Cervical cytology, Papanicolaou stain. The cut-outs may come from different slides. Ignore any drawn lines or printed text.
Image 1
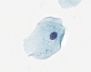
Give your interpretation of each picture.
The finding here is intermediate squamous cell(s).
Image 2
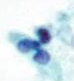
The finding here is polymorphonuclear neutrophil(s).
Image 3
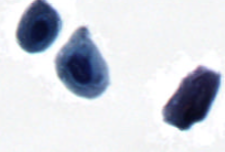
The finding here is squamous metaplasia.
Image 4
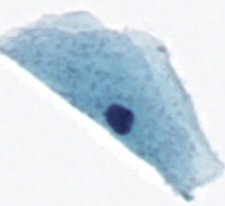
The finding here is superficial squamous cell(s).
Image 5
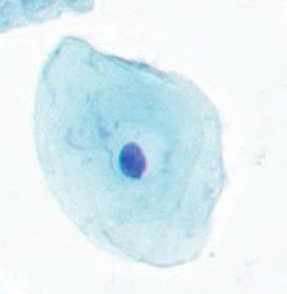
This shows intermediate squamous cell(s).
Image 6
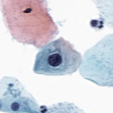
This shows low-grade squamous intraepithelial lesion (LSIL).
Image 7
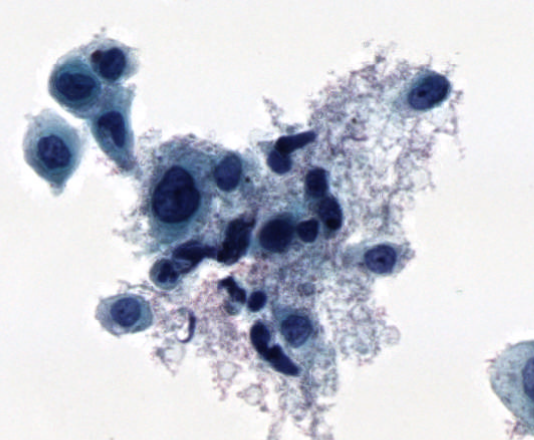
Squamous cell carcinoma (SCC).
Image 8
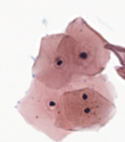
Superficial squamous cell(s).